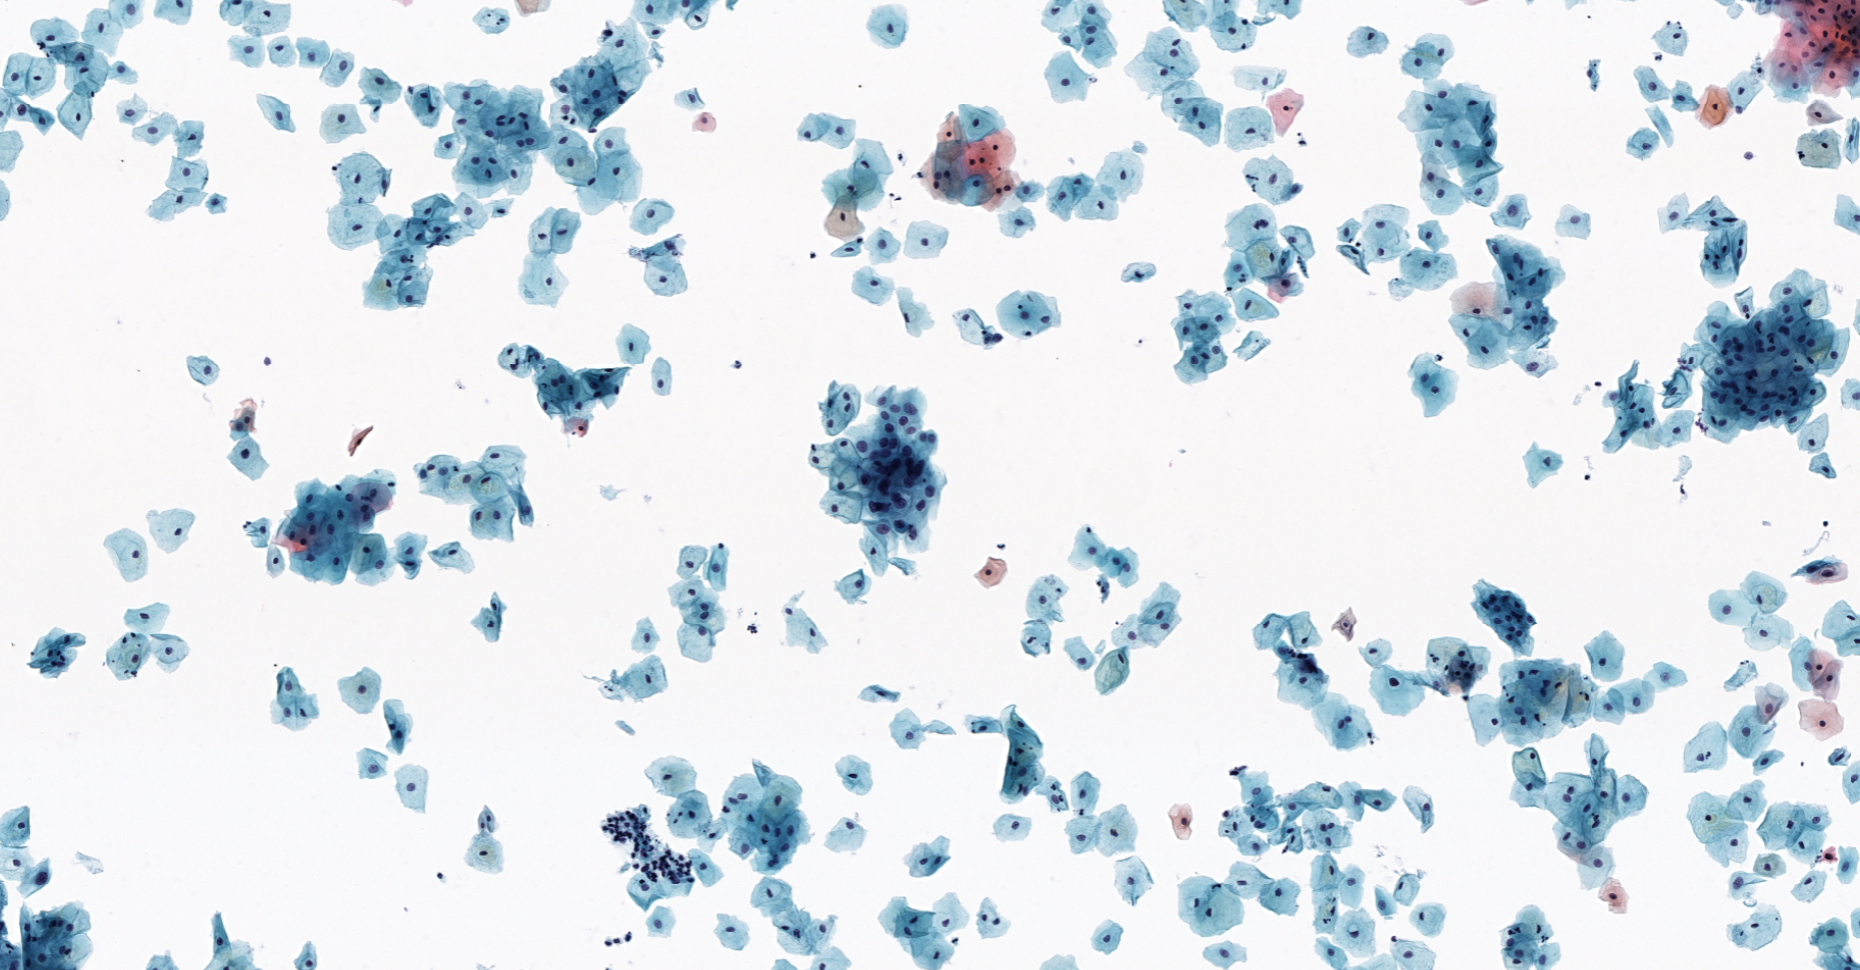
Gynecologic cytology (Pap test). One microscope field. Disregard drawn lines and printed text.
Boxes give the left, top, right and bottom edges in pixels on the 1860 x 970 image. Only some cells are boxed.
1. LSIL: left=778, top=379, right=983, bottom=571